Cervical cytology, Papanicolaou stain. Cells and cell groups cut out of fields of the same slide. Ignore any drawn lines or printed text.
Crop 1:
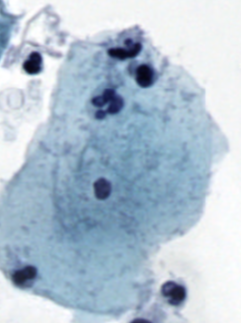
Seen here: superficial squamous cell(s) (category: normal cellular component).
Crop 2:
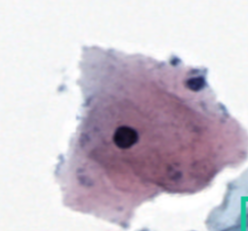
Seen here: superficial squamous cell(s) (category: normal cellular component).
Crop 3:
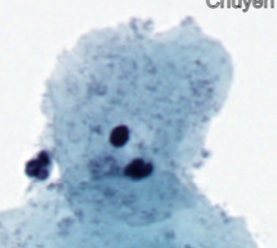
Interpretation: superficial squamous cell(s).
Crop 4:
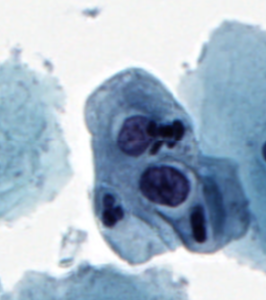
LSIL.
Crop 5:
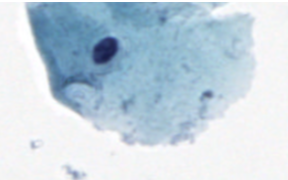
This shows intermediate squamous cell(s).
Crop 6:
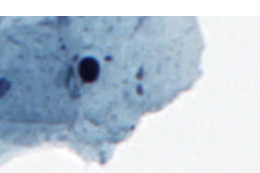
This shows superficial squamous cell(s).